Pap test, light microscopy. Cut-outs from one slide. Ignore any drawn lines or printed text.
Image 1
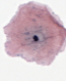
Read as superficial squamous cell(s).
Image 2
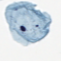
Seen here: intermediate squamous cell(s) (category: normal cellular component).
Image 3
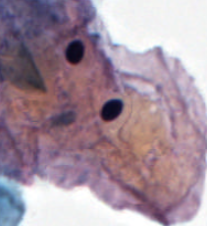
Seen here: superficial squamous cell(s) (category: normal cellular component).
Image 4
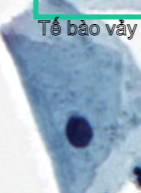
This shows intermediate squamous cell(s).
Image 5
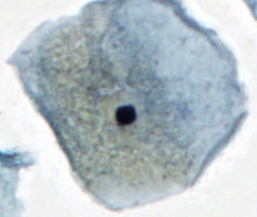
The finding here is superficial squamous cell(s).
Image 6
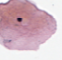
Superficial squamous cell(s). Category: normal cellular component.
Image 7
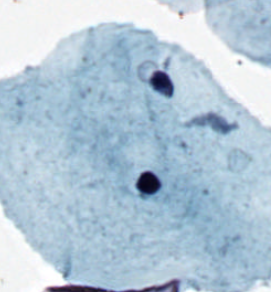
Interpretation: superficial squamous cell(s).
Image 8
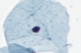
Seen here: superficial squamous cell(s) (category: normal cellular component).